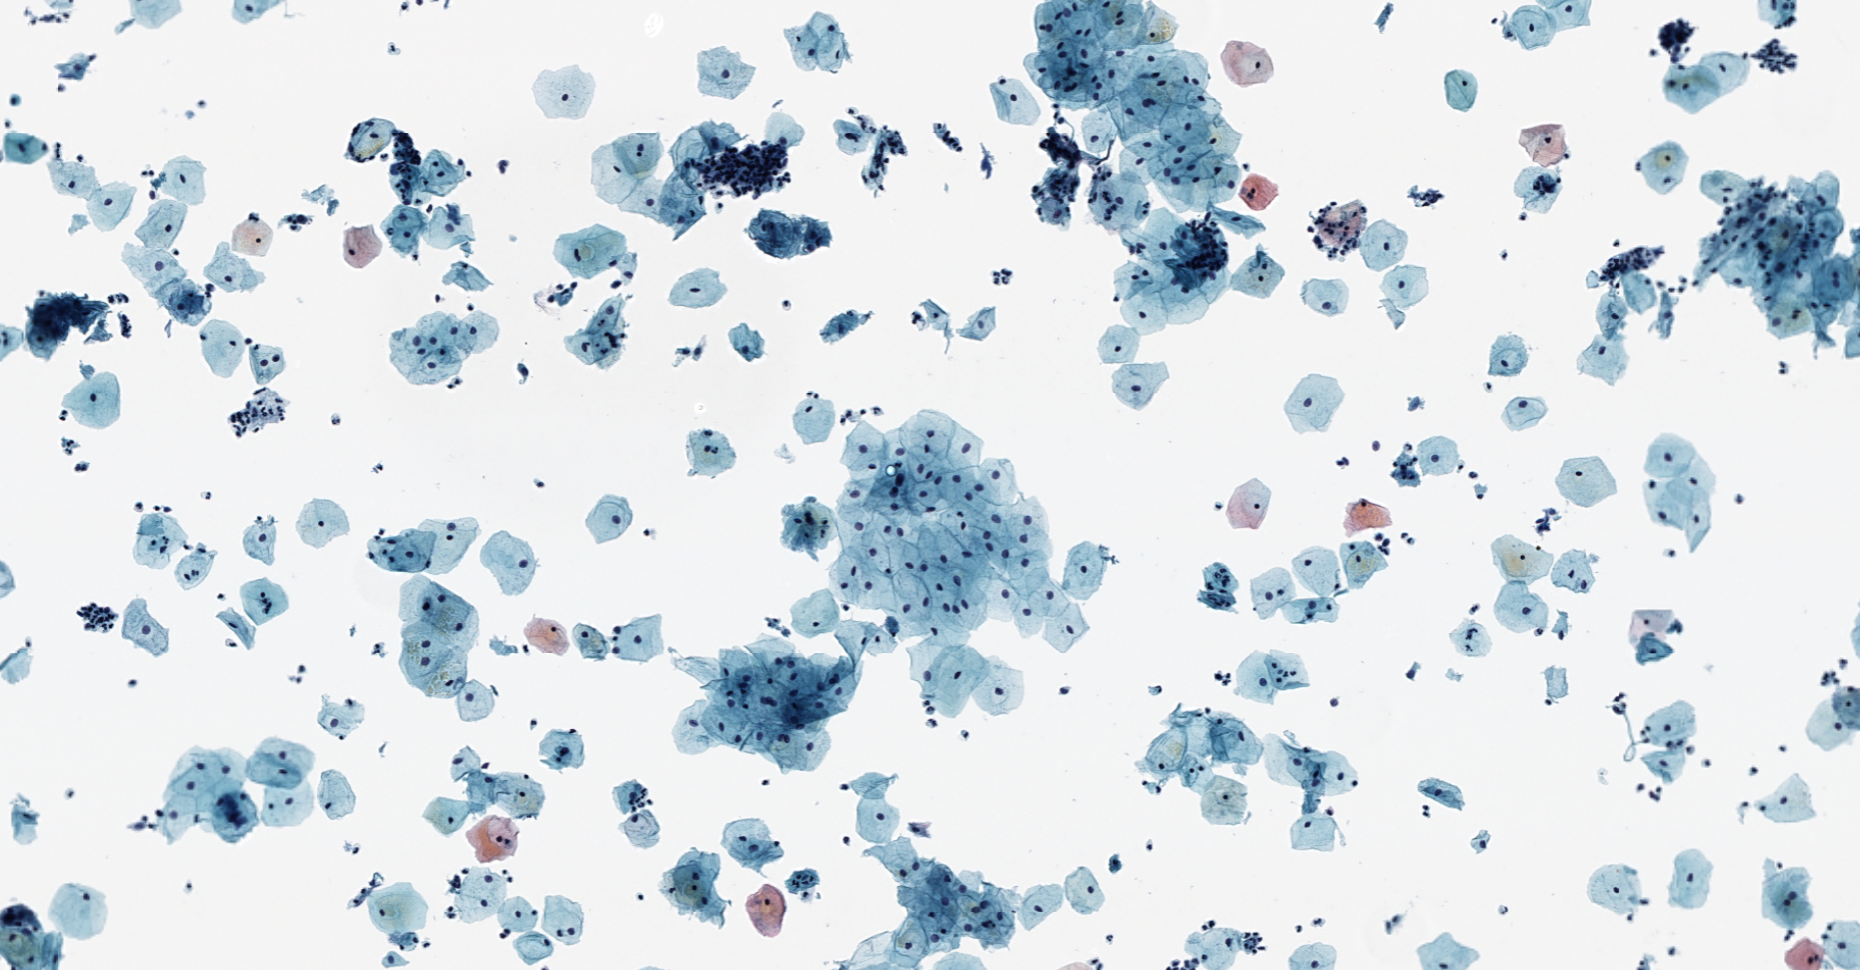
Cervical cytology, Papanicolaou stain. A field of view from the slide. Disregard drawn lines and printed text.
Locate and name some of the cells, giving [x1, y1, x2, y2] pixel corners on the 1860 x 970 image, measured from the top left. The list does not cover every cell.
- [380, 294, 493, 408]: intermediate squamous cell(s)
- [463, 809, 536, 874]: superficial squamous cell(s)
- [523, 606, 576, 665]: superficial squamous cell(s)
- [659, 626, 851, 775]: intermediate squamous cell(s)
- [745, 880, 791, 940]: superficial squamous cell(s)
- [1033, 12, 1236, 205]: intermediate squamous cell(s)
- [1114, 686, 1385, 852]: intermediate squamous cell(s)
- [1231, 468, 1276, 537]: superficial squamous cell(s)
- [1517, 113, 1580, 176]: superficial squamous cell(s)